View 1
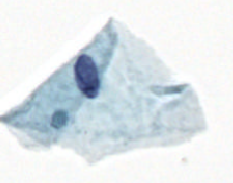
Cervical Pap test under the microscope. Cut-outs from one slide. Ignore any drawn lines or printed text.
Interpretation: intermediate squamous cell(s).
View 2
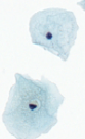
This shows superficial squamous cell(s).
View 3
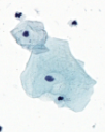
Seen here: superficial squamous cell(s) (category: normal cellular component).
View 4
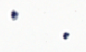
Interpretation: polymorphonuclear neutrophil(s).
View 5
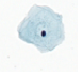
The finding here is superficial squamous cell(s).
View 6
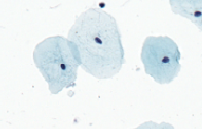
Seen here: superficial squamous cell(s) (category: normal cellular component).
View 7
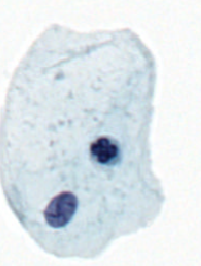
The finding here is intermediate squamous cell(s).
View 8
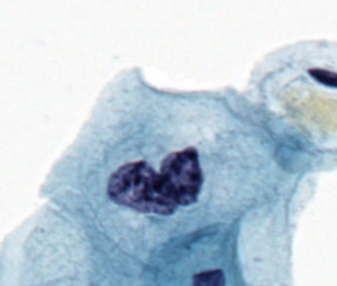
Interpretation: LSIL.